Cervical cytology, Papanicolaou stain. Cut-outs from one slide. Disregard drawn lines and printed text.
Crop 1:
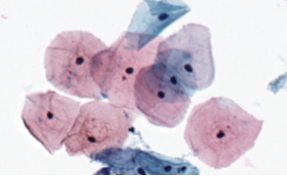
Superficial squamous cell(s).
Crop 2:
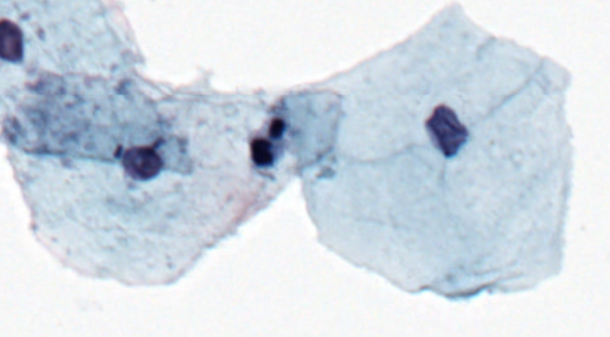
Intermediate squamous cell(s).
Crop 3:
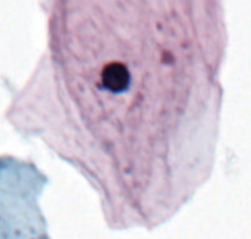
Read as superficial squamous cell(s).
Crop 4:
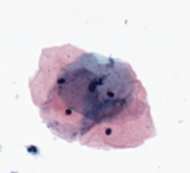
Interpretation: superficial squamous cell(s).
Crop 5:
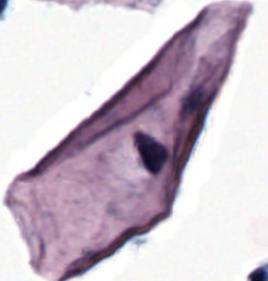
Read as superficial squamous cell(s).
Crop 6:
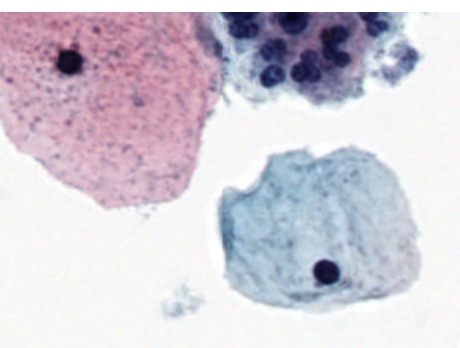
This shows superficial squamous cell(s).
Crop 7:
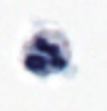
The finding here is neutrophil(s).
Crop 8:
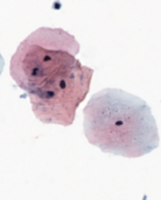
Seen here: superficial squamous cell(s) (category: normal cellular component).